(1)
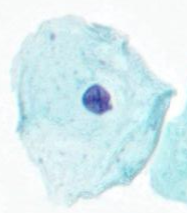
Cervical cytology, Papanicolaou stain.
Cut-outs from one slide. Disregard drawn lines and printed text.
Finding: intermediate squamous cell(s)
Category: normal cellular component
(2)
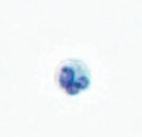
Finding: polymorphonuclear neutrophil(s)
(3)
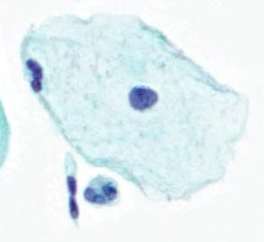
Finding: intermediate squamous cell(s)
Category: normal cellular component
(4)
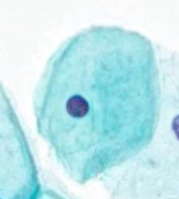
Finding: superficial squamous cell(s)
Category: normal cellular component
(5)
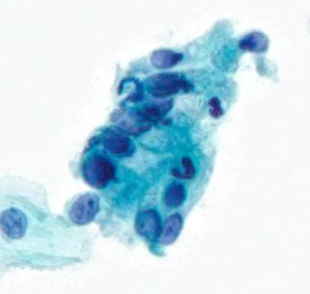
Finding: endocervical glandular cell(s)
Category: normal cellular component